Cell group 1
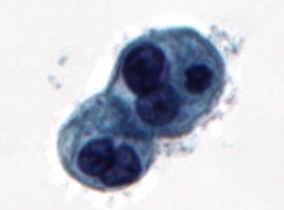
Pap test, light microscopy.
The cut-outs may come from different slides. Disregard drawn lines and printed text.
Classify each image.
ASC-H. Category: epithelial cell abnormality, squamous.
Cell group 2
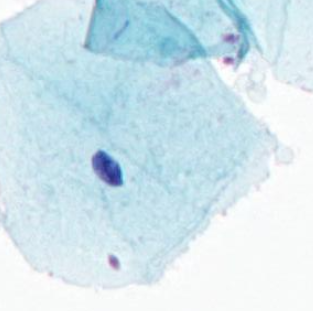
Interpretation: intermediate squamous cell(s).
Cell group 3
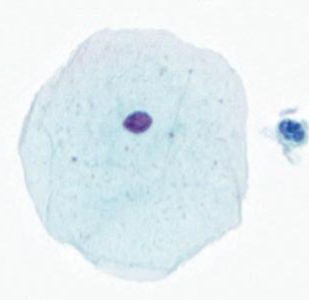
Interpretation: superficial squamous cell(s).
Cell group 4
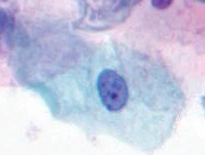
Intermediate squamous cell(s). Category: normal cellular component.
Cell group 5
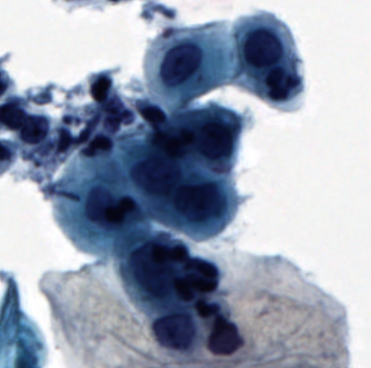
Interpretation: parabasal cell(s).
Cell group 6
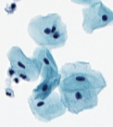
The finding here is superficial squamous cell(s).
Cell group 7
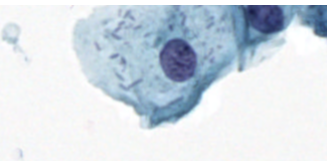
The finding here is intermediate squamous cell(s).
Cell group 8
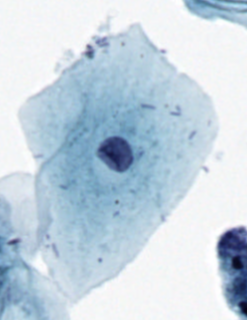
Seen here: intermediate squamous cell(s) (category: normal cellular component).